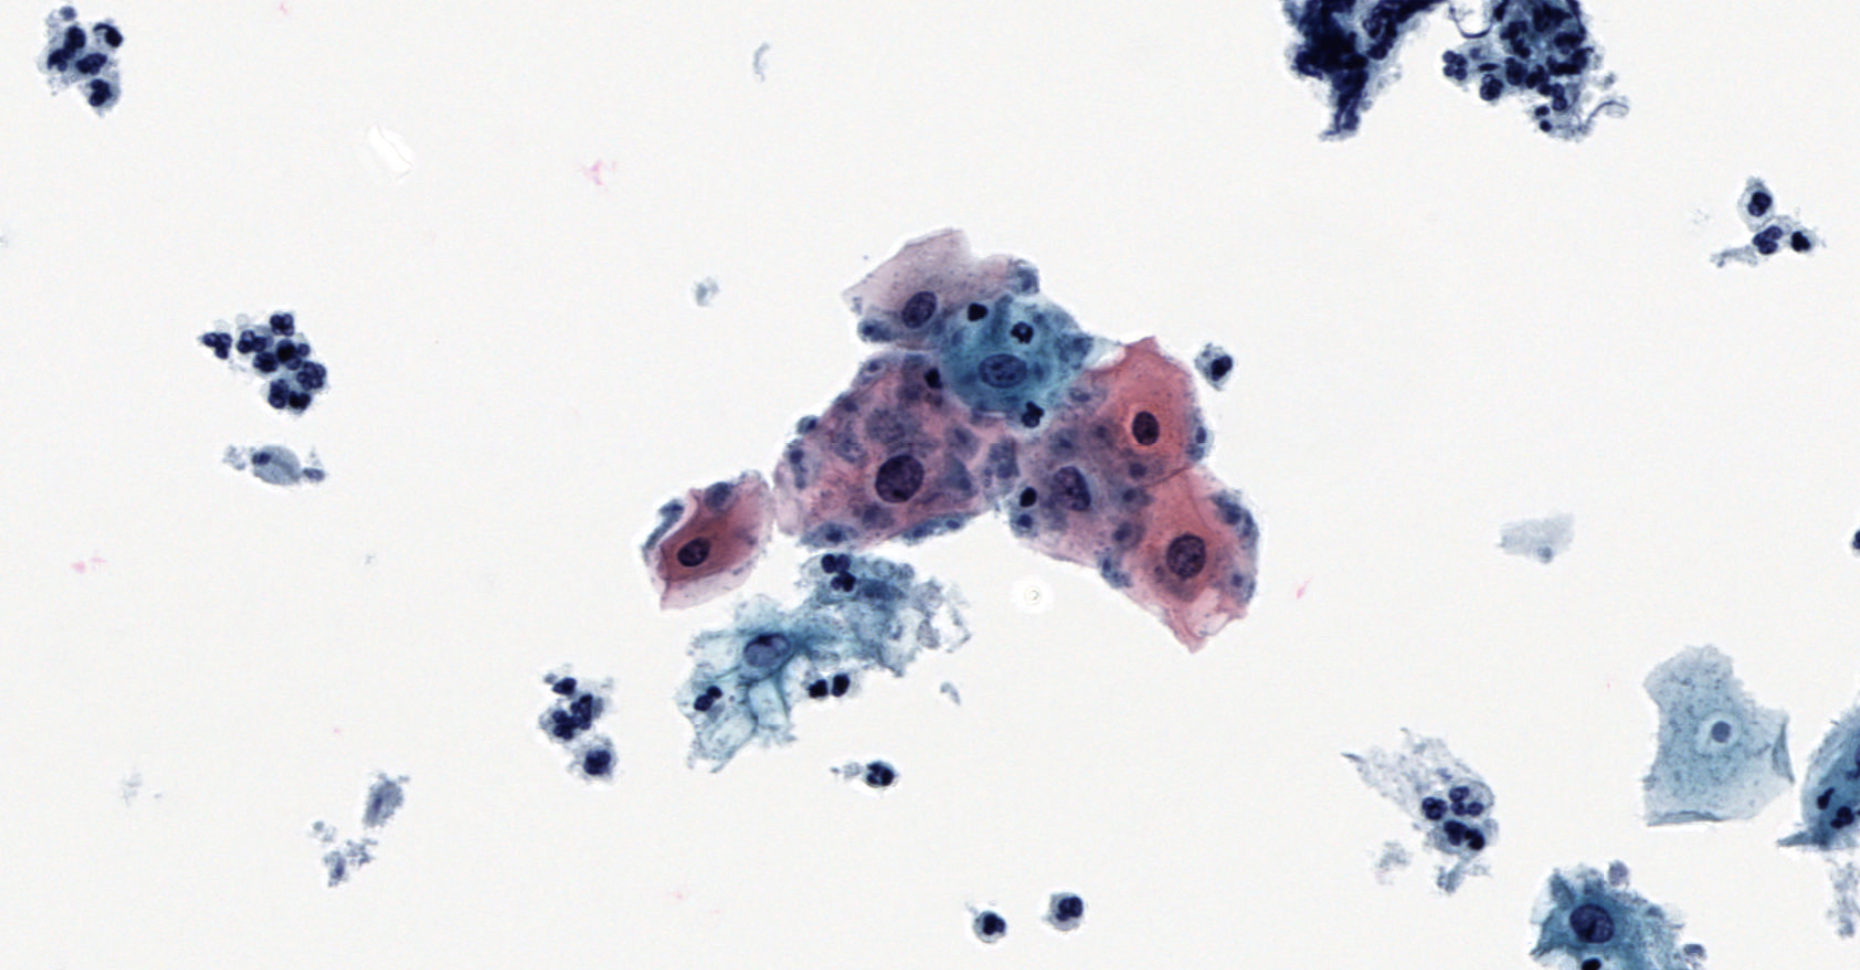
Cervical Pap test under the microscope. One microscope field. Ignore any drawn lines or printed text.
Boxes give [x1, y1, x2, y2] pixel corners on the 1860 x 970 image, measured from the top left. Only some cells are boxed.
Squamous cell(s) with repair at [664, 210, 1348, 669]
Gardnerella vaginalis at [1499, 829, 1733, 970]